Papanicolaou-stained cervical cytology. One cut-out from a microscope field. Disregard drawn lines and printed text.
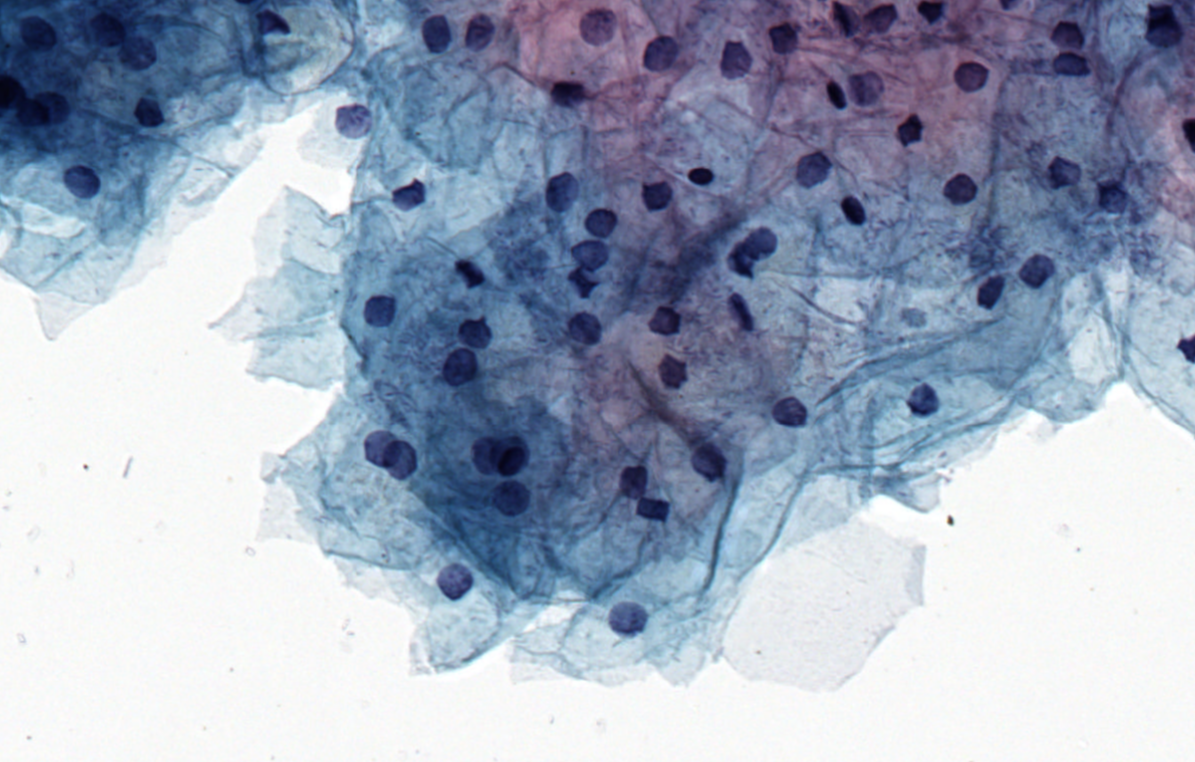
{"finding": "intermediate squamous cell(s)", "category": "normal cellular component"}